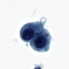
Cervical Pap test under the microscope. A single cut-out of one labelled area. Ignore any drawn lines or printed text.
Finding: squamous metaplasia
Category: non-neoplastic finding